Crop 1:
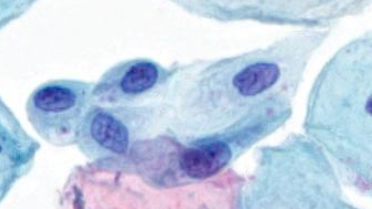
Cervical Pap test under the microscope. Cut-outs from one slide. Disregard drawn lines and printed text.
Squamous metaplasia. Category: non-neoplastic finding.
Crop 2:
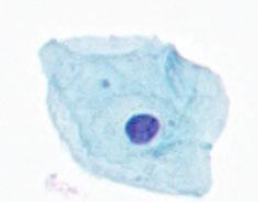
This shows intermediate squamous cell(s).
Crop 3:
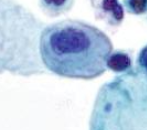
This shows ASC-H.